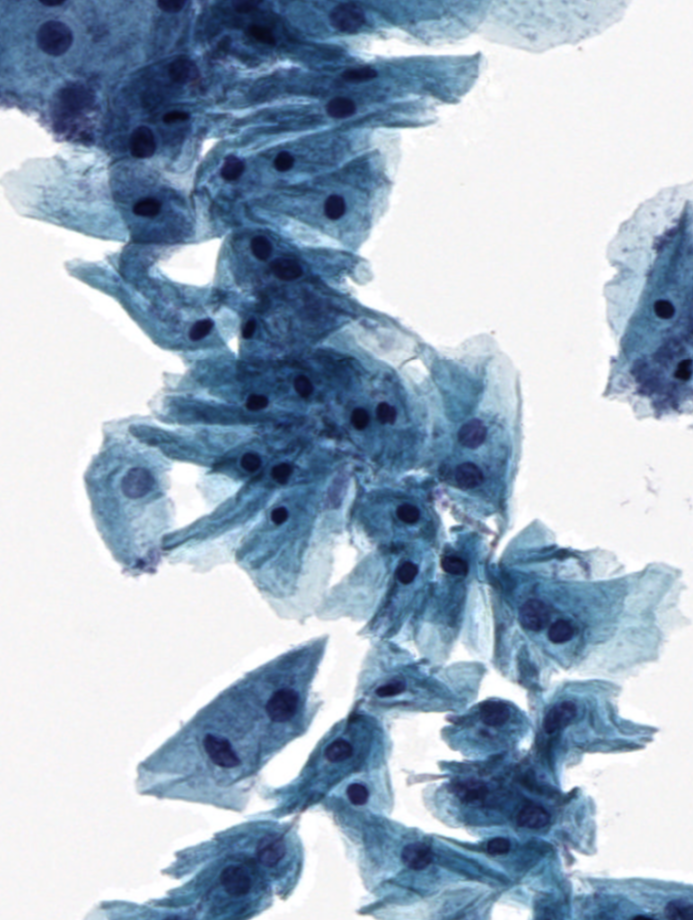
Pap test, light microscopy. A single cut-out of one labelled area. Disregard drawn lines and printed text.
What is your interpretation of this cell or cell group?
Read as intermediate squamous cell(s).